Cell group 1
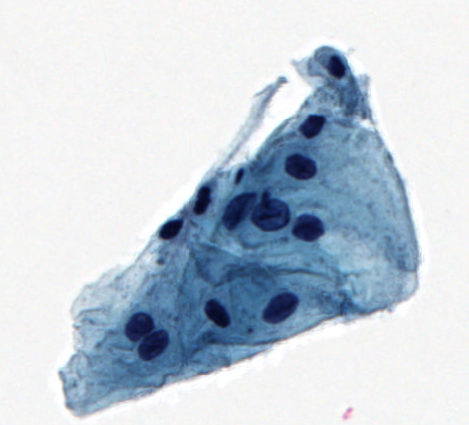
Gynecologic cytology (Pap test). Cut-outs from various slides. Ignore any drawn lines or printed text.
Intermediate squamous cell(s). Category: normal cellular component.
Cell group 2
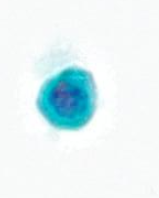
Squamous metaplasia. Category: non-neoplastic finding.
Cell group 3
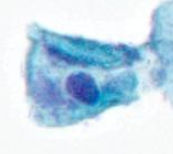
The finding here is Gardnerella vaginalis (shift in flora suggestive of bacterial vaginosis).
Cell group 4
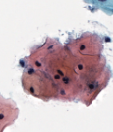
Superficial squamous cell(s). Category: normal cellular component.
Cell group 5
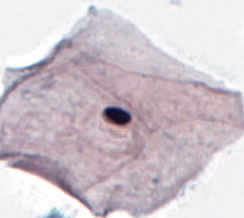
Superficial squamous cell(s). Category: normal cellular component.